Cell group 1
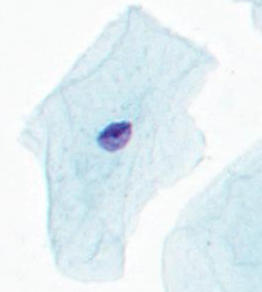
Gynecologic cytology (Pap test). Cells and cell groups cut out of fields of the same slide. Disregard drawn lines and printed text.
Finding: intermediate squamous cell(s)
Category: normal cellular component
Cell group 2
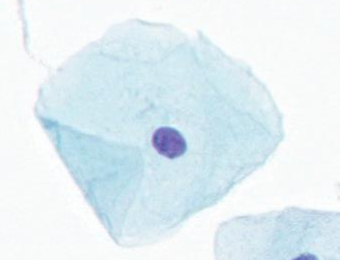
Finding: intermediate squamous cell(s)
Category: normal cellular component